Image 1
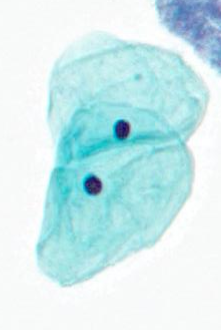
Cervical cytology, Papanicolaou stain.
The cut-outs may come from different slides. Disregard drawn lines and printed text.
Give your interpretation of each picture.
Superficial squamous cell(s). Category: normal cellular component.
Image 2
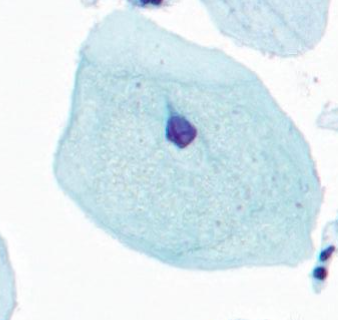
Intermediate squamous cell(s). Category: normal cellular component.
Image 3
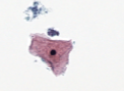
The finding here is superficial squamous cell(s).
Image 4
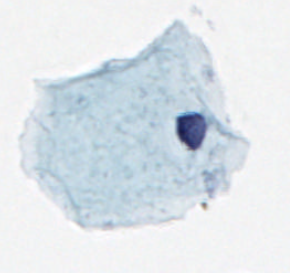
Intermediate squamous cell(s).
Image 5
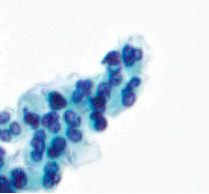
Polymorphonuclear neutrophil(s).